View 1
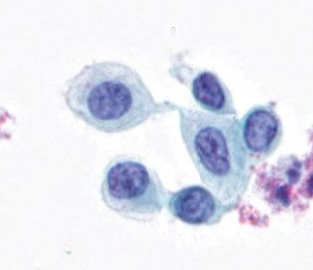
Cervical cytology, Papanicolaou stain.
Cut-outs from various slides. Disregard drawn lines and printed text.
This shows high-grade squamous intraepithelial lesion (HSIL).
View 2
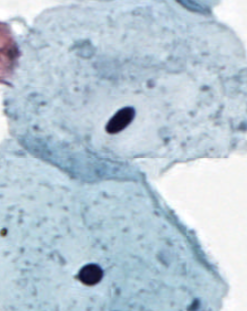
Read as superficial squamous cell(s).
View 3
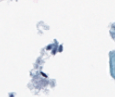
The finding here is Trichomonas vaginalis.
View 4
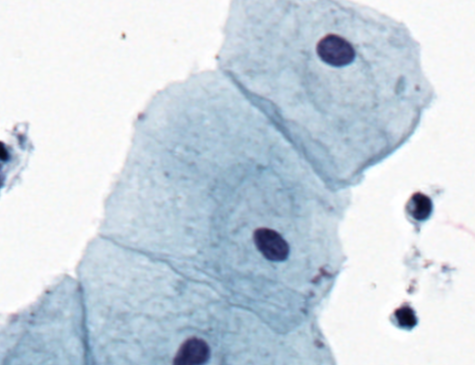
Read as intermediate squamous cell(s).
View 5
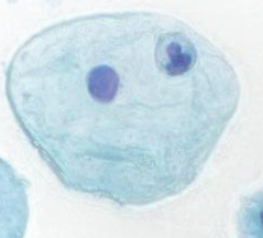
Intermediate squamous cell(s). Category: normal cellular component.